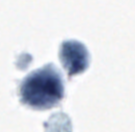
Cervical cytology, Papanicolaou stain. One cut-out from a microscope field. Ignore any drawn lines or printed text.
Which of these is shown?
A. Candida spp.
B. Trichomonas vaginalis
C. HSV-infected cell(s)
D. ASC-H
B. Trichomonas vaginalis